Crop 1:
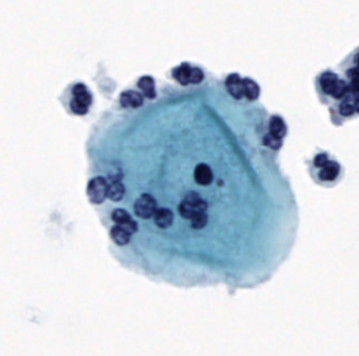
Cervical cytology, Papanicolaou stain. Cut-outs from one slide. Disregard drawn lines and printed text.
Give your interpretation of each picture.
Seen here: superficial squamous cell(s) (category: normal cellular component).
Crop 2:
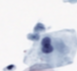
Trichomonas vaginalis. Category: organism.
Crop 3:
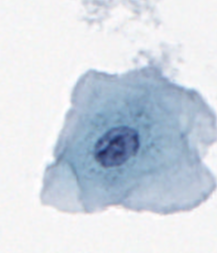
Read as intermediate squamous cell(s).
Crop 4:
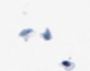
The finding here is Trichomonas vaginalis.
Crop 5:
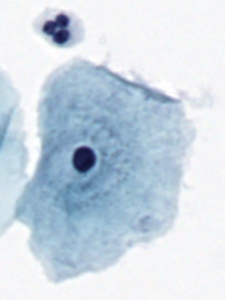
Superficial squamous cell(s).
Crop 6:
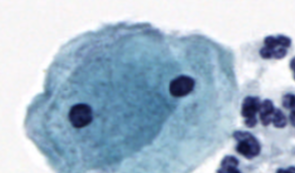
Superficial squamous cell(s).
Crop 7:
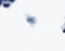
Trichomonas vaginalis. Category: organism.
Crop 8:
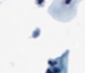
Trichomonas vaginalis. Category: organism.